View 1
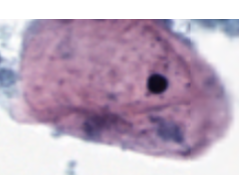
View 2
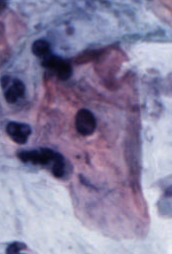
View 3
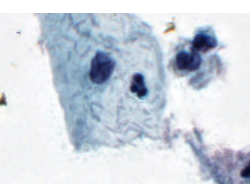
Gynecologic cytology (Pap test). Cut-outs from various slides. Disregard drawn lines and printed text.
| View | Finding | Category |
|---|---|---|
| 1 | superficial squamous cell(s) | normal cellular component |
| 2 | superficial squamous cell(s) | normal cellular component |
| 3 | intermediate squamous cell(s) | normal cellular component |